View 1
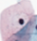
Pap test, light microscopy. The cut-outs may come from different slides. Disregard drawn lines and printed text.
{"finding": "superficial squamous cell(s)", "category": "normal cellular component"}
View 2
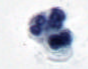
{"finding": "neutrophil(s)"}
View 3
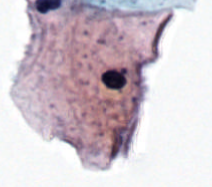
{"finding": "superficial squamous cell(s)", "category": "normal cellular component"}
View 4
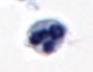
{"finding": "neutrophil(s)"}
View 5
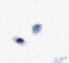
{"finding": "Trichomonas vaginalis", "category": "organism"}